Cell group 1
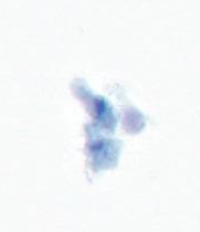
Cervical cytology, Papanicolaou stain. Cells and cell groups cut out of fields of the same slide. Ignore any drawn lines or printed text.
This shows Trichomonas vaginalis.
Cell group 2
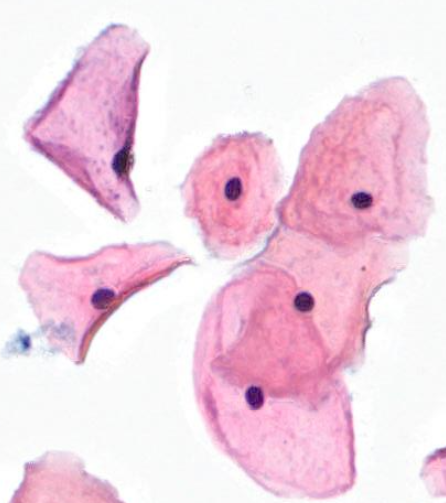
Superficial squamous cell(s).
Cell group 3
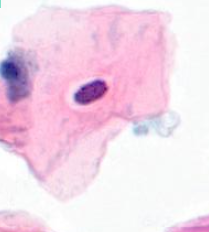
Superficial squamous cell(s). Category: normal cellular component.
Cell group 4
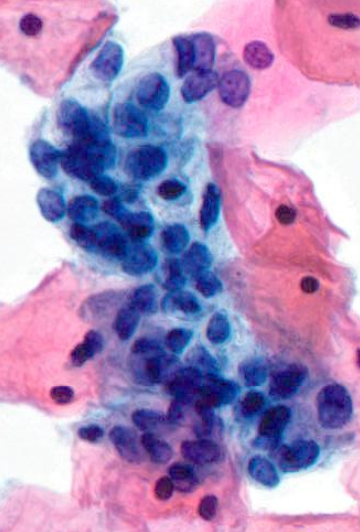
Endocervical cell(s).
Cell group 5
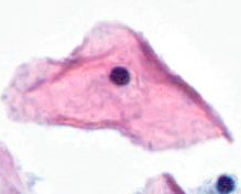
The finding here is superficial squamous cell(s).